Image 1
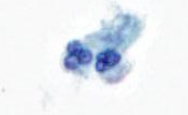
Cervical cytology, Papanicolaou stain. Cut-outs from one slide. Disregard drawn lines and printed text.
Neutrophil(s).
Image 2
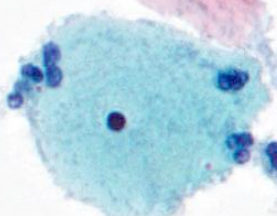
Superficial squamous cell(s). Category: normal cellular component.
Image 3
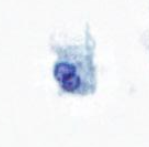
Read as neutrophil(s).
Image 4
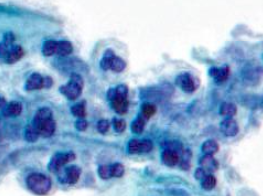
Interpretation: neutrophil(s).